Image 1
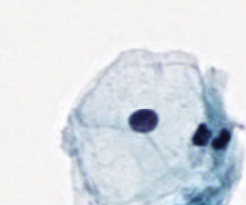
Cervical Pap test under the microscope.
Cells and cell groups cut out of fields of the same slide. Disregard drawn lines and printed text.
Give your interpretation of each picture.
The finding here is superficial squamous cell(s).
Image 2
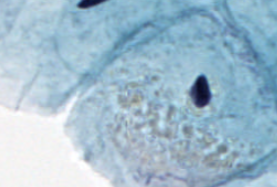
Superficial squamous cell(s). Category: normal cellular component.
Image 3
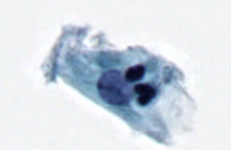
This shows intermediate squamous cell(s).